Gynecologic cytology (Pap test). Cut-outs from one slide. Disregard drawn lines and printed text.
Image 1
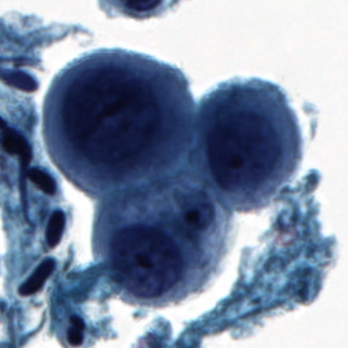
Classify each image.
Read as atypical glandular cells, favor neoplastic.
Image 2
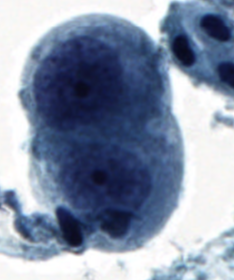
Seen here: atypical glandular cells, favor neoplastic (category: epithelial cell abnormality, glandular).